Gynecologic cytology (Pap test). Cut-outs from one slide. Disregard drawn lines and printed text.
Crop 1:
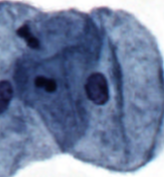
Seen here: intermediate squamous cell(s) (category: normal cellular component).
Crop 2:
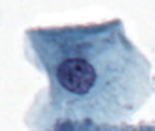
Seen here: intermediate squamous cell(s) (category: normal cellular component).
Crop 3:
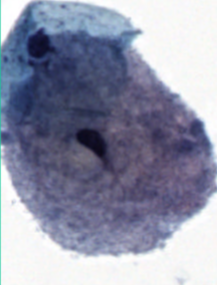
Interpretation: intermediate squamous cell(s).
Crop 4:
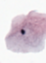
The finding here is superficial squamous cell(s).
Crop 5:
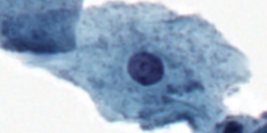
This shows intermediate squamous cell(s).
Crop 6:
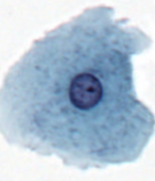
Intermediate squamous cell(s). Category: normal cellular component.